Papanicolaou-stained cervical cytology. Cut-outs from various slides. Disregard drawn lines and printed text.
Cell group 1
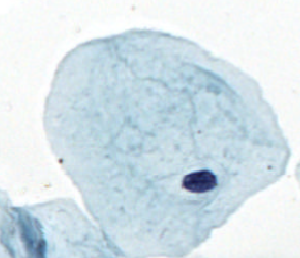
Finding: intermediate squamous cell(s)
Category: normal cellular component
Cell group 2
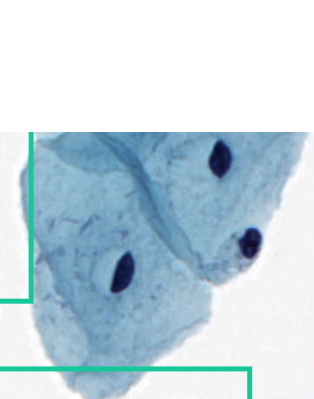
Finding: superficial squamous cell(s)
Category: normal cellular component
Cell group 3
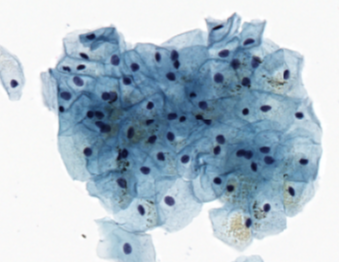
Finding: intermediate squamous cell(s)
Category: normal cellular component